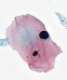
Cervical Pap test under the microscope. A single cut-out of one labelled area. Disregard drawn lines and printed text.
Superficial squamous cell(s). Category: normal cellular component.